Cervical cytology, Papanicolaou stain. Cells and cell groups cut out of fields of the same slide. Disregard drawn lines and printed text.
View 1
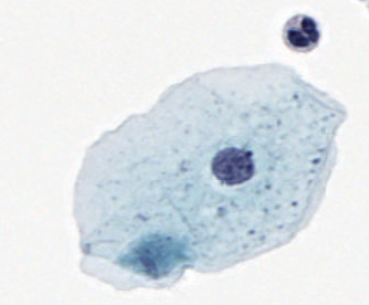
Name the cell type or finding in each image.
Interpretation: intermediate squamous cell(s).
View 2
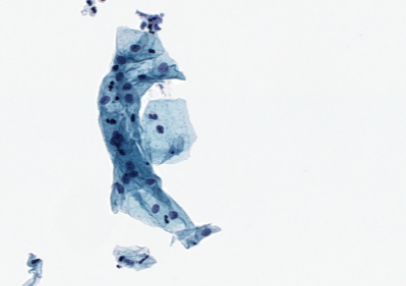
Seen here: squamous metaplasia (category: non-neoplastic finding).
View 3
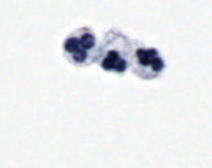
Polymorphonuclear neutrophil(s).